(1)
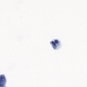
Pap test, light microscopy.
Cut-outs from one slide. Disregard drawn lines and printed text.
Polymorphonuclear neutrophil(s).
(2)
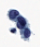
Atypical squamous cells, cannot exclude HSIL (ASC-H). Category: epithelial cell abnormality, squamous.